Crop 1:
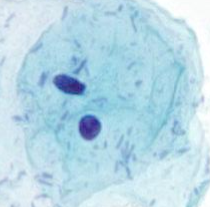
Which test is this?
Gynecologic cytology (Pap test).
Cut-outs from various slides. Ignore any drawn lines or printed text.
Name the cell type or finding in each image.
This shows superficial squamous cell(s).
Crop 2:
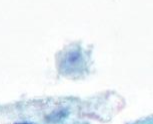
Trichomonas vaginalis.
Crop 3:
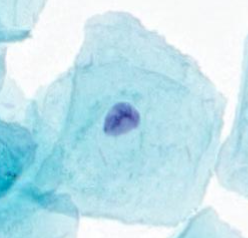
This shows intermediate squamous cell(s).
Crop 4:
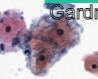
Seen here: Gardnerella vaginalis (category: organism).
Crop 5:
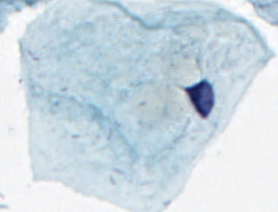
This shows intermediate squamous cell(s).
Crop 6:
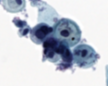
Interpretation: HSIL.